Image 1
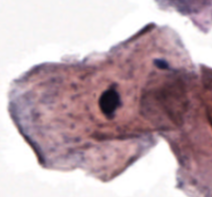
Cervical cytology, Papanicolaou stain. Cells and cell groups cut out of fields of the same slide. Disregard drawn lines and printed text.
Finding: superficial squamous cell(s)
Category: normal cellular component
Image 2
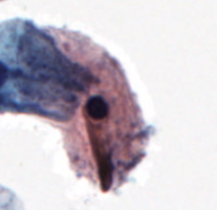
Finding: superficial squamous cell(s)
Category: normal cellular component
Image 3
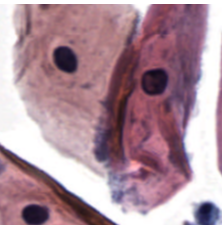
Finding: superficial squamous cell(s)
Category: normal cellular component
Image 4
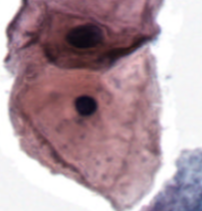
Finding: superficial squamous cell(s)
Category: normal cellular component